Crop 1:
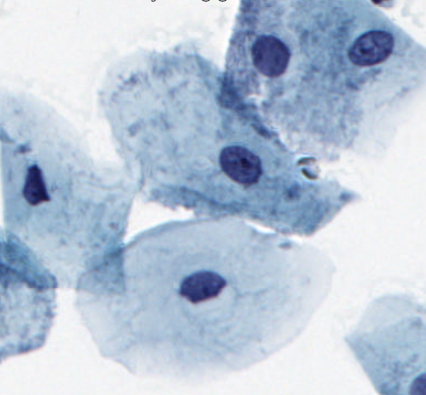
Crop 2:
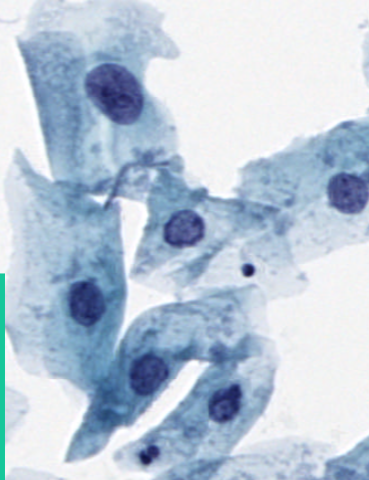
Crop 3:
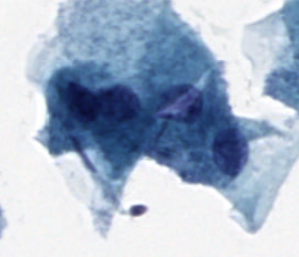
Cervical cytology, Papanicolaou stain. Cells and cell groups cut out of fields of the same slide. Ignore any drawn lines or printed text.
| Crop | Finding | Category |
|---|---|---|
| 1 | intermediate squamous cell(s) | normal cellular component |
| 2 | fungal organisms morphologically consistent with Candida spp. | organism |
| 3 | fungal organisms morphologically consistent with Candida spp. | organism |